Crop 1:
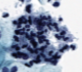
Cervical Pap test under the microscope.
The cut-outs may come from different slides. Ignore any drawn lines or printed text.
{"finding": "neutrophil(s)"}
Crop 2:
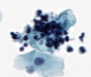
{"finding": "neutrophil(s)"}
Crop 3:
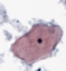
{"finding": "superficial squamous cell(s)", "category": "normal cellular component"}
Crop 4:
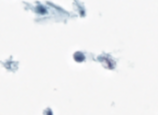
{"finding": "Trichomonas vaginalis", "category": "organism"}
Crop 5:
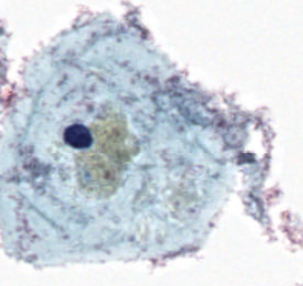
{"finding": "superficial squamous cell(s)", "category": "normal cellular component"}
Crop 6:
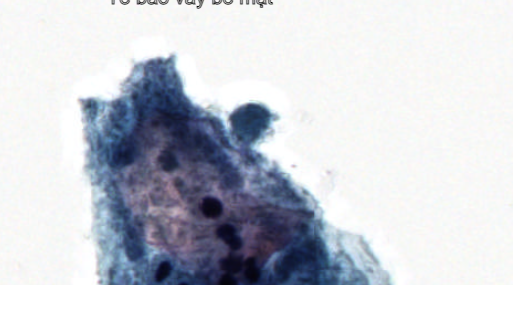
{"finding": "superficial squamous cell(s)", "category": "normal cellular component"}